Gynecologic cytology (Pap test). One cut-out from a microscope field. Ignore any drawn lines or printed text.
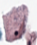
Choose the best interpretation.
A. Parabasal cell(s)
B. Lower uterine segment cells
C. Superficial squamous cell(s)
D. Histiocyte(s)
C. Superficial squamous cell(s)